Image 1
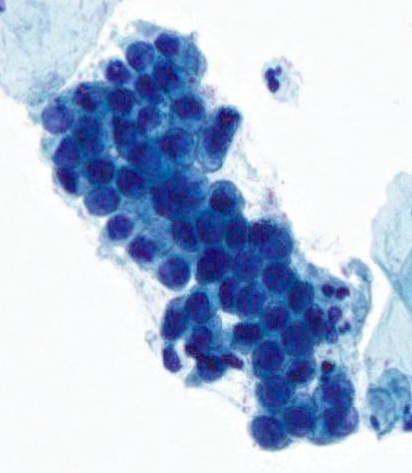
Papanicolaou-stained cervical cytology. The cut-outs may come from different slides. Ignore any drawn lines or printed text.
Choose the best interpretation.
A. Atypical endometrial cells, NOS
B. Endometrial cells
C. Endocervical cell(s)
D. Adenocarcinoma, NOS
C. Endocervical cell(s)
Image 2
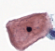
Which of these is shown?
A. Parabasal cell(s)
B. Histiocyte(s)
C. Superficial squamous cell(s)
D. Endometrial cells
C. Superficial squamous cell(s)
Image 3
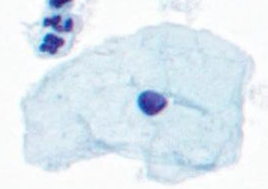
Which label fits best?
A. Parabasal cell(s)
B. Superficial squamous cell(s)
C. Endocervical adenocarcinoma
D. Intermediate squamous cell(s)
D. Intermediate squamous cell(s)